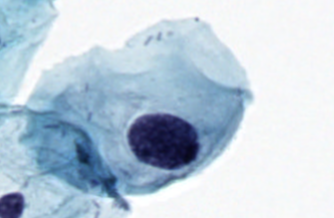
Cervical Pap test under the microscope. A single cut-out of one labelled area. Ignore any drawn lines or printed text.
Low-grade squamous intraepithelial lesion (LSIL). Category: epithelial cell abnormality, squamous.